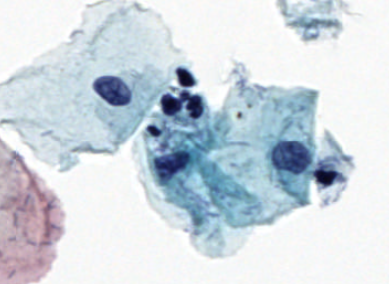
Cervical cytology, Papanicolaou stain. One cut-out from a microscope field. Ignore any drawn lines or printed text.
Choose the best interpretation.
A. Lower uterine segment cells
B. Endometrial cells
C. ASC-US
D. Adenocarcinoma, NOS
C. ASC-US